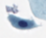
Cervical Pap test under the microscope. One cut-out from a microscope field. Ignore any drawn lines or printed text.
This shows squamous metaplasia.